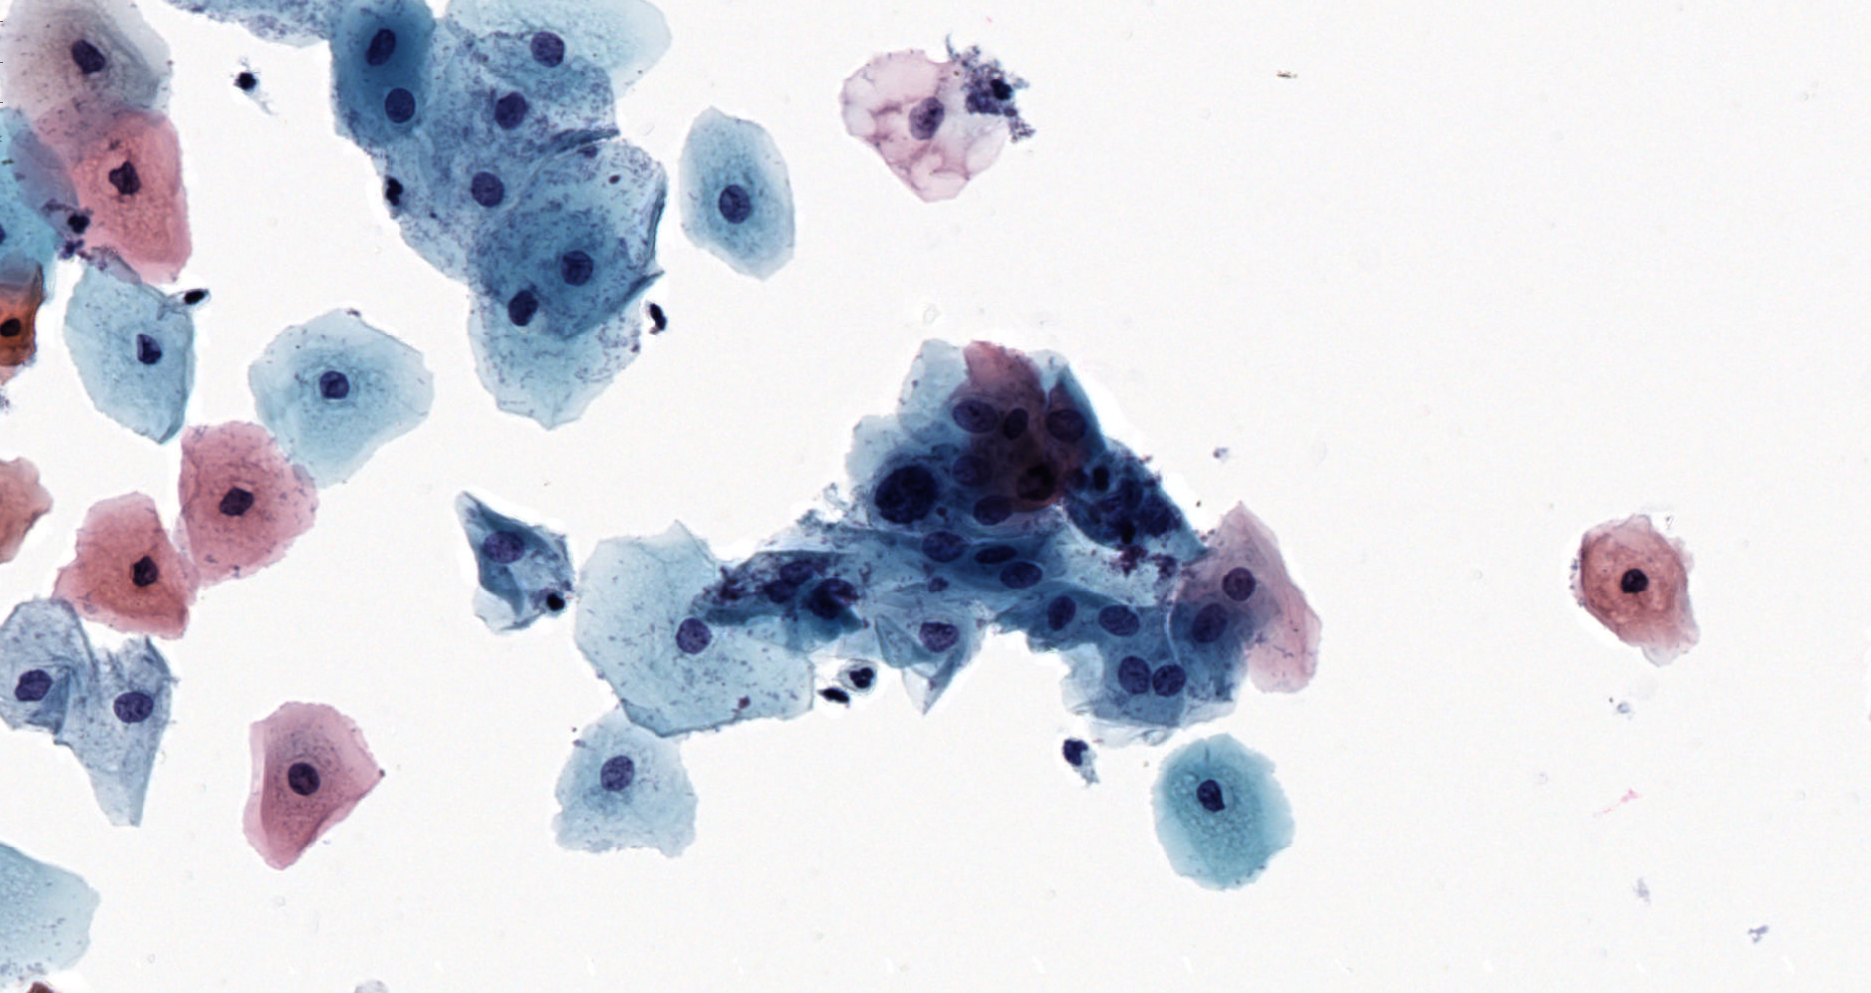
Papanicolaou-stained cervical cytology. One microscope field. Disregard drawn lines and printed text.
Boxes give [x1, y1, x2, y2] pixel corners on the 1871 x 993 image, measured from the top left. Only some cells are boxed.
Superficial squamous cell(s) at [28, 222, 226, 450]
Superficial squamous cell(s) at [36, 456, 224, 651]
Superficial squamous cell(s) at [1543, 465, 1757, 694]